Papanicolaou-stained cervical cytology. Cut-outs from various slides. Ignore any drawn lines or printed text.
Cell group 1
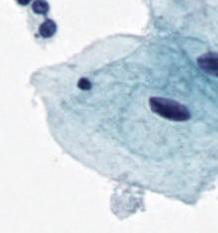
This shows intermediate squamous cell(s).
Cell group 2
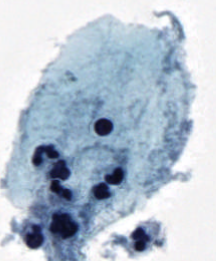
The finding here is superficial squamous cell(s).
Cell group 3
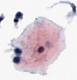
Read as superficial squamous cell(s).
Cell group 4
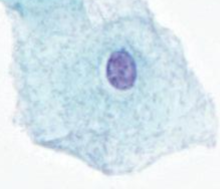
This shows intermediate squamous cell(s).
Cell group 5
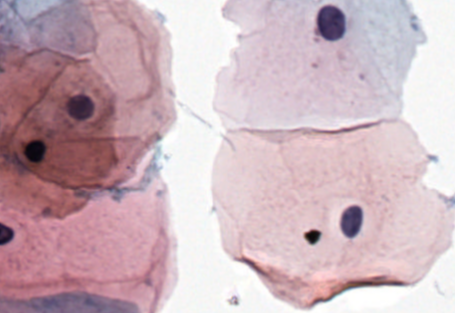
Seen here: superficial squamous cell(s) (category: normal cellular component).
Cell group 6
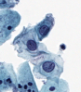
LSIL. Category: epithelial cell abnormality, squamous.
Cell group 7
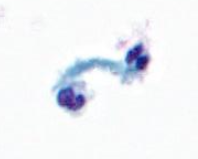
The finding here is polymorphonuclear neutrophil(s).
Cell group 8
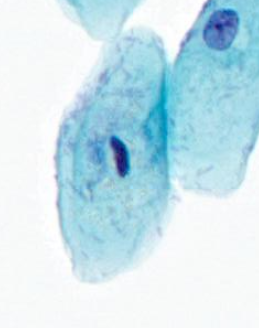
This shows superficial squamous cell(s).